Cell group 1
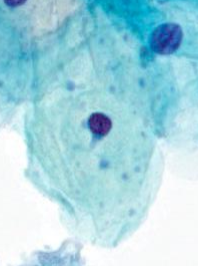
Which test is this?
Pap test, light microscopy.
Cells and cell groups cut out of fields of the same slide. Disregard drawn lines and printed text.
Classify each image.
ASC-US. Category: epithelial cell abnormality, squamous.
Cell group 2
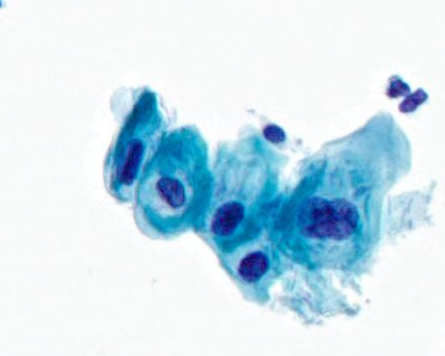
Seen here: LSIL (category: epithelial cell abnormality, squamous).
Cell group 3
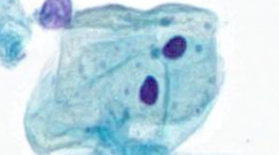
Read as ASC-US.
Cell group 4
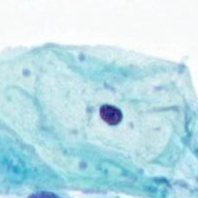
The finding here is superficial squamous cell(s).
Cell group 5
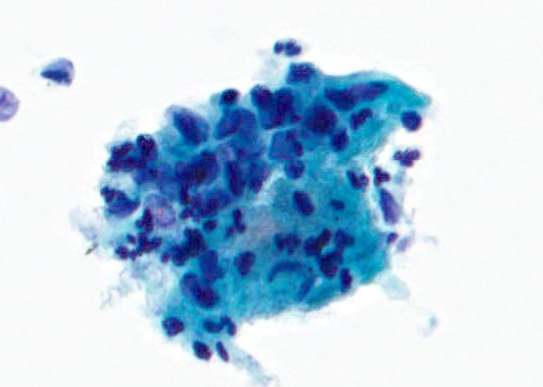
Interpretation: LSIL.
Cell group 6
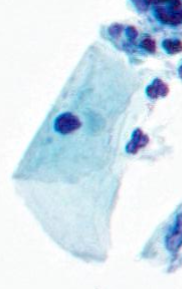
Interpretation: ASC-US.